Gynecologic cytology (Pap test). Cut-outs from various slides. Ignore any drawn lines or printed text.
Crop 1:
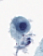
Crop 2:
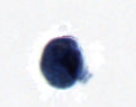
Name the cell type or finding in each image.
Crop 1: parabasal cell(s)
Crop 2: basal cell(s)